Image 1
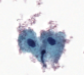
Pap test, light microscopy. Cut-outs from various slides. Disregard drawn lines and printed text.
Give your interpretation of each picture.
Squamous metaplasia.
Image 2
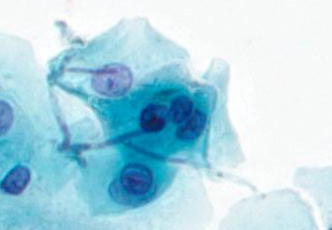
Seen here: fungal organisms morphologically consistent with Candida spp. (category: organism).
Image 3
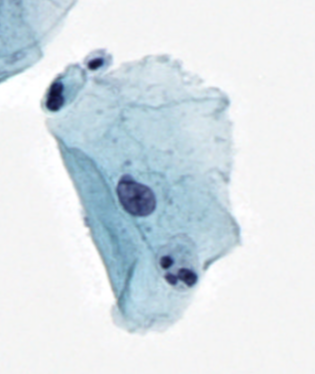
Interpretation: intermediate squamous cell(s).
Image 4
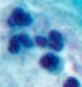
Interpretation: neutrophil(s).
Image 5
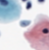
Trichomonas vaginalis. Category: organism.
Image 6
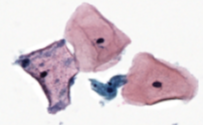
Superficial squamous cell(s). Category: normal cellular component.
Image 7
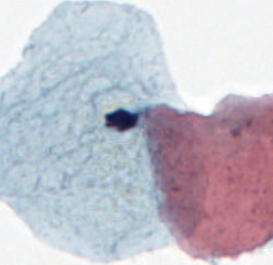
Superficial squamous cell(s). Category: normal cellular component.
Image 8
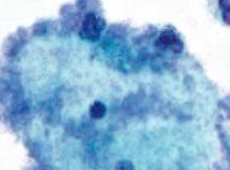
This shows Gardnerella vaginalis (shift in flora suggestive of bacterial vaginosis).